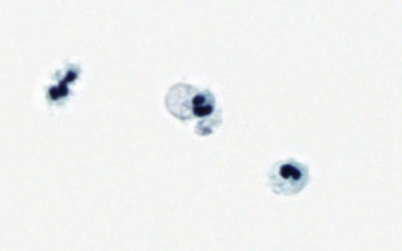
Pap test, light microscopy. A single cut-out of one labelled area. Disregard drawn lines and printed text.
This shows neutrophil(s).